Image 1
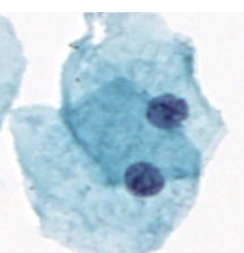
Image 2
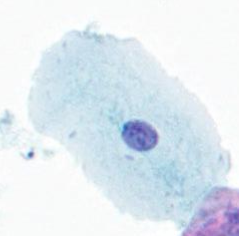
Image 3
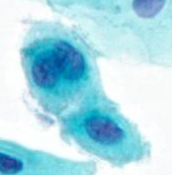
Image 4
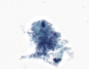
Cervical Pap test under the microscope.
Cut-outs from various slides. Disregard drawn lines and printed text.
Image 1: intermediate squamous cell(s)
Image 2: intermediate squamous cell(s)
Image 3: squamous metaplasia
Image 4: Gardnerella vaginalis